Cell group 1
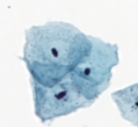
Papanicolaou-stained cervical cytology.
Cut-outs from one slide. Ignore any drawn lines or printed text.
{"finding": "superficial squamous cell(s)", "category": "normal cellular component"}
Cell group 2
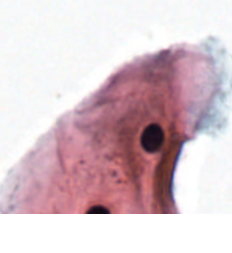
{"finding": "superficial squamous cell(s)", "category": "normal cellular component"}
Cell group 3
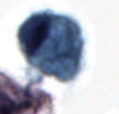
{"finding": "endocervical cell(s)", "category": "normal cellular component"}
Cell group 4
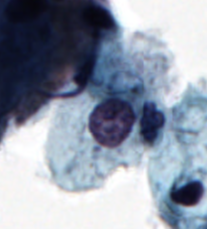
{"finding": "ASC-US", "category": "epithelial cell abnormality, squamous"}
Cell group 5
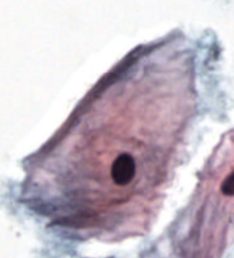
{"finding": "superficial squamous cell(s)", "category": "normal cellular component"}
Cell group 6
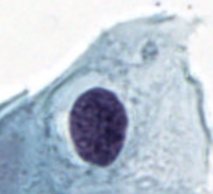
{"finding": "LSIL", "category": "epithelial cell abnormality, squamous"}